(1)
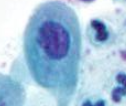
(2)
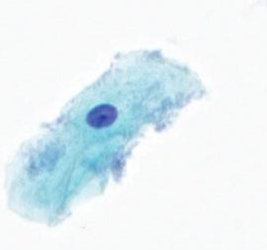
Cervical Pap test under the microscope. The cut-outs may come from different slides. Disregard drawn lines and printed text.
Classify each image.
Image 1: squamous metaplasia
Image 2: intermediate squamous cell(s)